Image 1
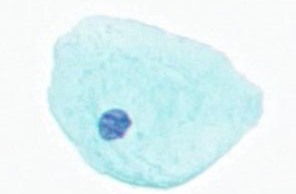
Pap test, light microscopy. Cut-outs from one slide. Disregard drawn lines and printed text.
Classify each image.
Seen here: intermediate squamous cell(s) (category: normal cellular component).
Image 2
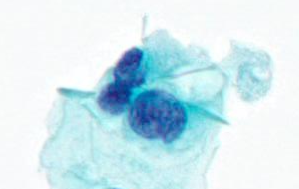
This shows atypical squamous cells, cannot exclude HSIL (ASC-H).
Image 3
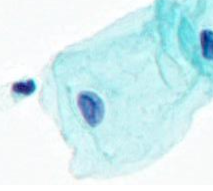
Intermediate squamous cell(s). Category: normal cellular component.
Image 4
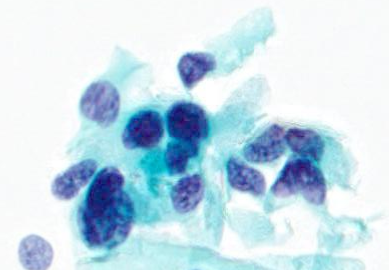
HSIL.